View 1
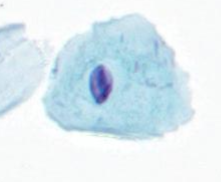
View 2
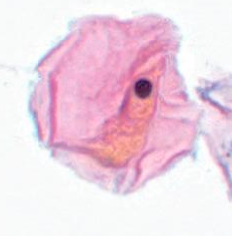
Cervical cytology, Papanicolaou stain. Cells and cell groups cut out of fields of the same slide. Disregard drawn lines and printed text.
View 1: intermediate squamous cell(s)
View 2: superficial squamous cell(s)